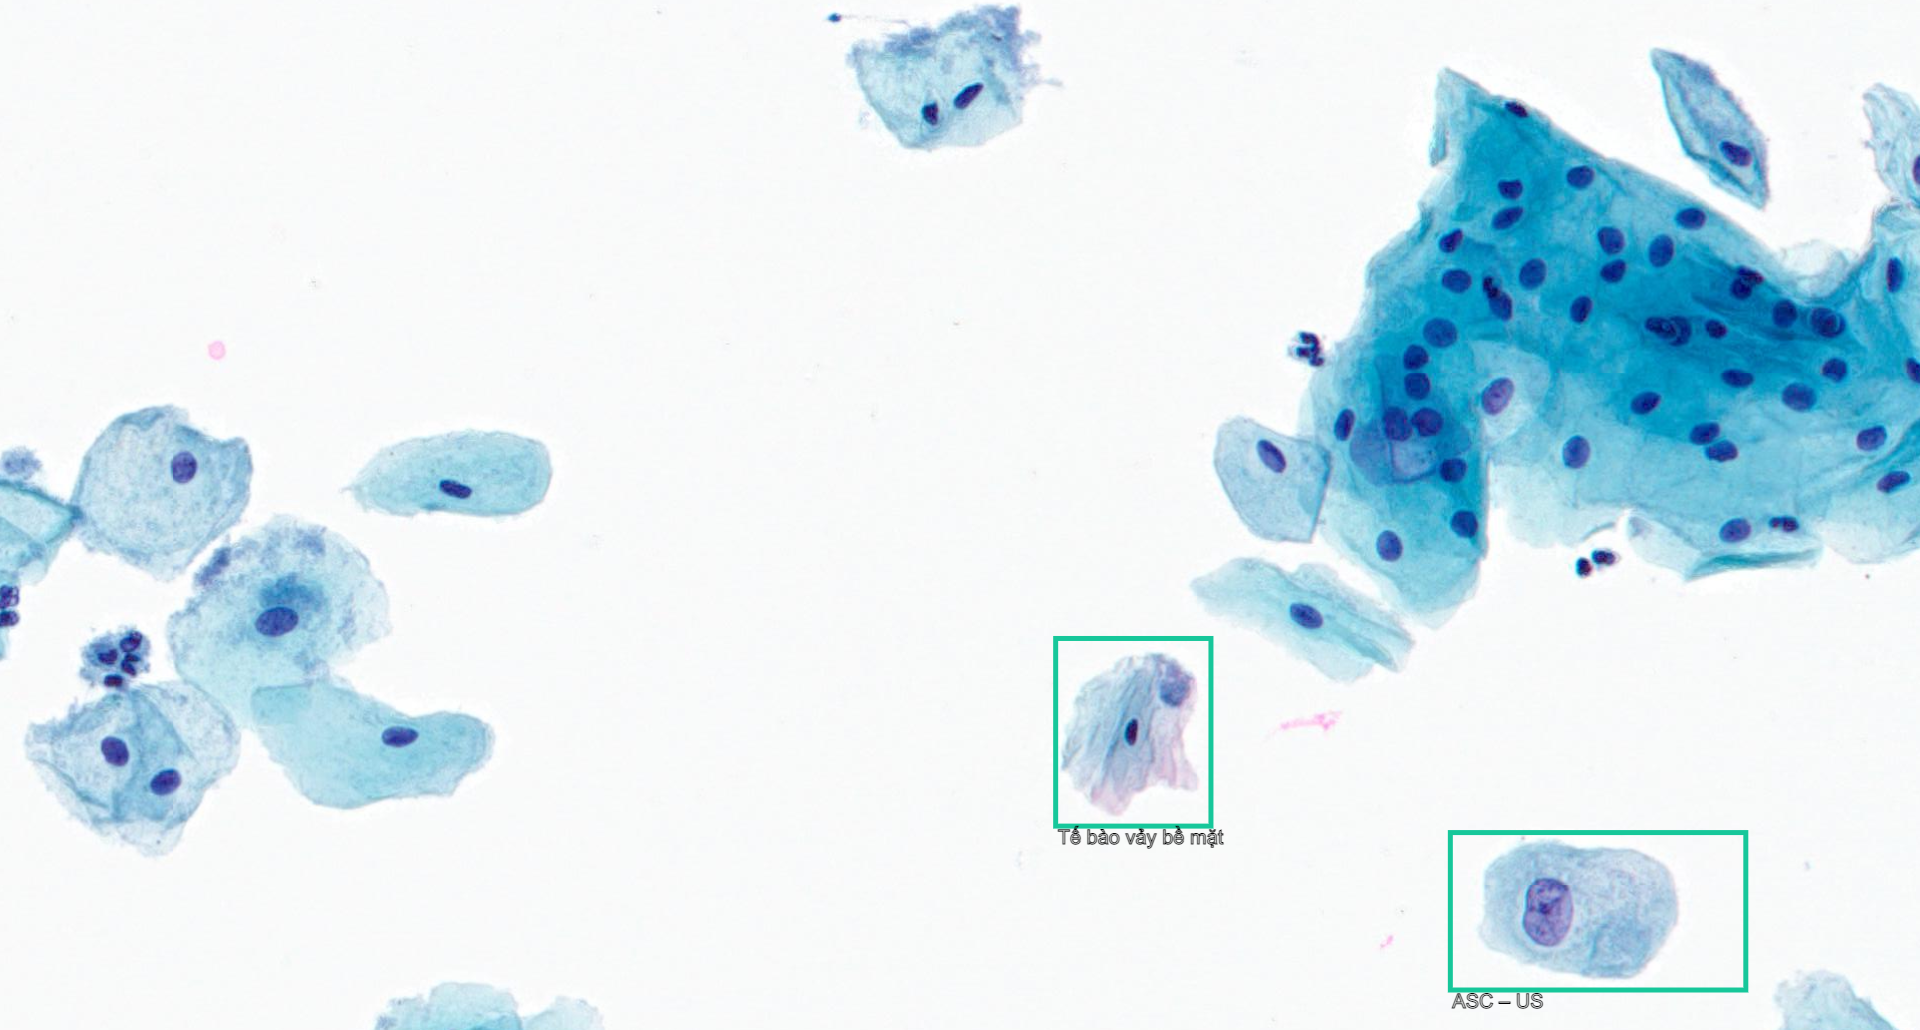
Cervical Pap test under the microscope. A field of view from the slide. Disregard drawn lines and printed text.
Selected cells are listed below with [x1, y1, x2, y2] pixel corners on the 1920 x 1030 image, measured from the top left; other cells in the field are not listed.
- [68, 382, 264, 576]: intermediate squamous cell(s)
- [238, 679, 516, 826]: intermediate squamous cell(s)
- [337, 410, 605, 544]: superficial squamous cell(s)
- [818, 9, 1066, 192]: superficial squamous cell(s)
- [1056, 638, 1211, 826]: superficial squamous cell(s)
- [1450, 833, 1746, 990]: LSIL